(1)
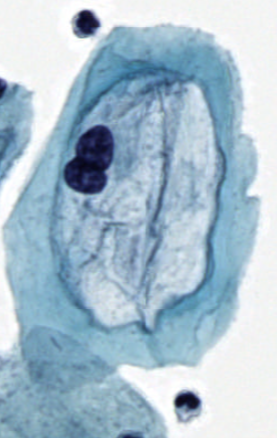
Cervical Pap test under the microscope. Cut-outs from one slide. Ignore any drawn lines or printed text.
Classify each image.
The finding here is low-grade squamous intraepithelial lesion (LSIL).
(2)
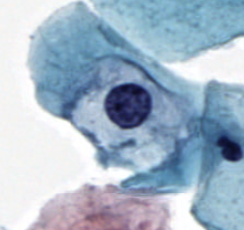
Read as low-grade squamous intraepithelial lesion (LSIL).
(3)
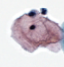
The finding here is superficial squamous cell(s).
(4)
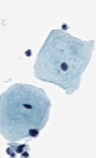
Intermediate squamous cell(s).
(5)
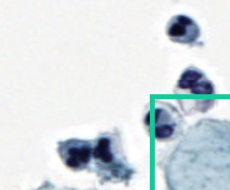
The finding here is neutrophil(s).
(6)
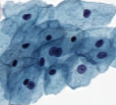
This shows intermediate squamous cell(s).
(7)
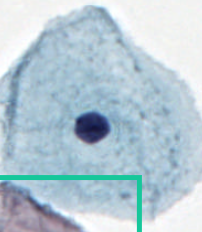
Read as intermediate squamous cell(s).
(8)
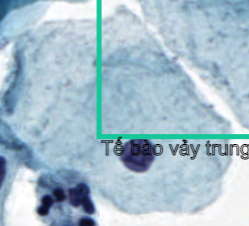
Seen here: intermediate squamous cell(s) (category: normal cellular component).